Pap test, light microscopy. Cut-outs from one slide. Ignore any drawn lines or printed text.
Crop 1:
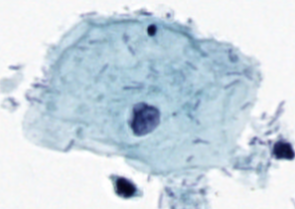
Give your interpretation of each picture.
Read as intermediate squamous cell(s).
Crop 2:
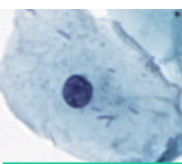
The finding here is intermediate squamous cell(s).
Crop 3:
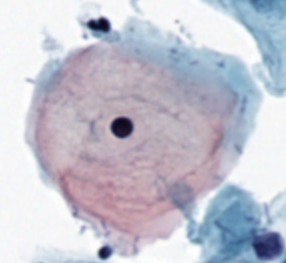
Superficial squamous cell(s).